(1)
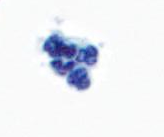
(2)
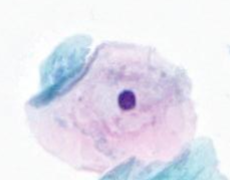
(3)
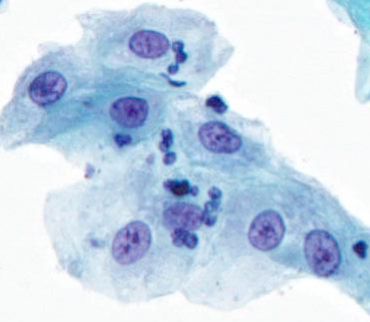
Cervical Pap test under the microscope.
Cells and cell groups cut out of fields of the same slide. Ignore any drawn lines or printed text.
Image 1: polymorphonuclear neutrophil(s)
Image 2: superficial squamous cell(s)
Image 3: squamous cell(s) with repair